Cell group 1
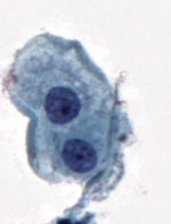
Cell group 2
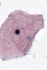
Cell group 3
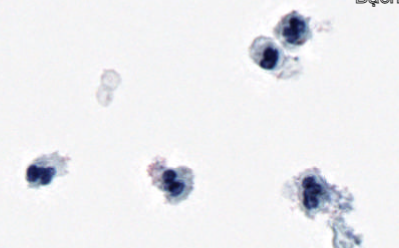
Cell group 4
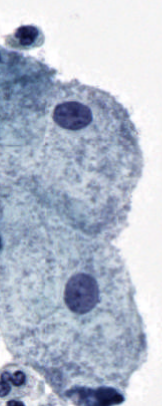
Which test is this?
Papanicolaou-stained cervical cytology.
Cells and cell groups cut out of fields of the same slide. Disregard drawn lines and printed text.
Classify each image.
Cell group 1: squamous cell(s) with repair
Cell group 2: superficial squamous cell(s)
Cell group 3: neutrophil(s)
Cell group 4: intermediate squamous cell(s)